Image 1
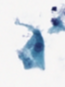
Papanicolaou-stained cervical cytology.
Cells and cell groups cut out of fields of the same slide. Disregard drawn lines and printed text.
Squamous metaplasia.
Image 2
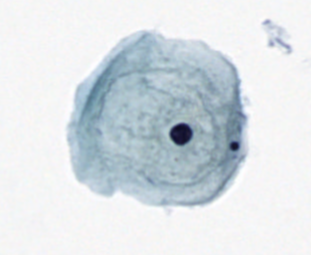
Read as superficial squamous cell(s).
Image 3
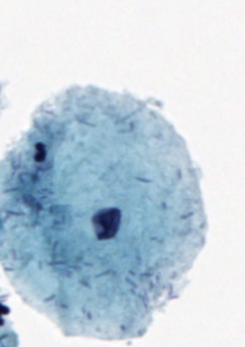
Seen here: superficial squamous cell(s) (category: normal cellular component).